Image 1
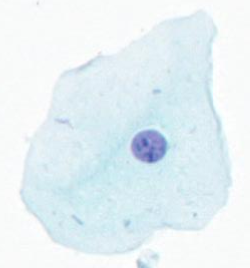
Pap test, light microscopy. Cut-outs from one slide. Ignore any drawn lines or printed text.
{"finding": "intermediate squamous cell(s)", "category": "normal cellular component"}
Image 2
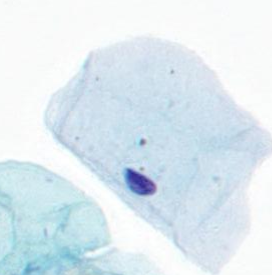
{"finding": "superficial squamous cell(s)", "category": "normal cellular component"}
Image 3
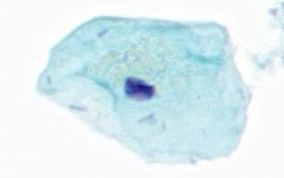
{"finding": "intermediate squamous cell(s)", "category": "normal cellular component"}
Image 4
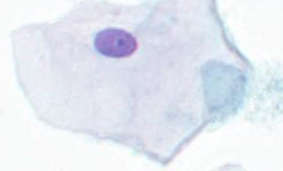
{"finding": "intermediate squamous cell(s)", "category": "normal cellular component"}